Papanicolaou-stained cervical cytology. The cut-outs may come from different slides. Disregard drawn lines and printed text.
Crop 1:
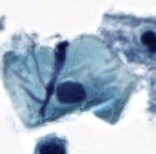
The finding here is intermediate squamous cell(s).
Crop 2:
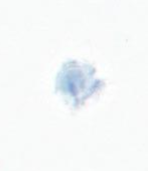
Seen here: Trichomonas vaginalis (category: organism).
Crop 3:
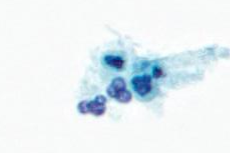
This shows polymorphonuclear neutrophil(s).
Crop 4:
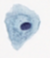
Intermediate squamous cell(s).